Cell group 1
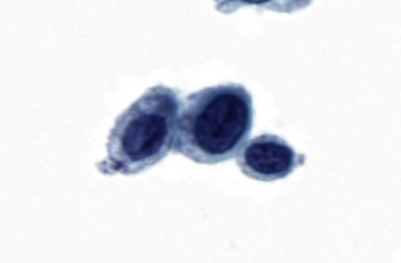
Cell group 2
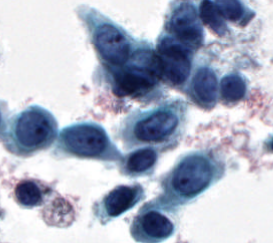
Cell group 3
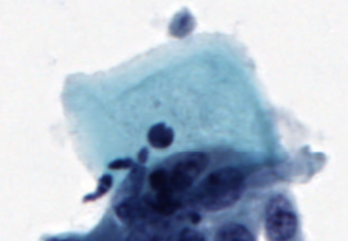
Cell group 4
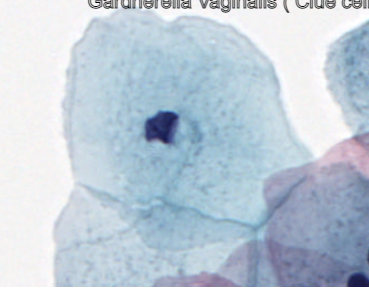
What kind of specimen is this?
Pap test, light microscopy.
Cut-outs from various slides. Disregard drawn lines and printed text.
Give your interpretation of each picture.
Cell group 1: high-grade squamous intraepithelial lesion (HSIL)
Cell group 2: squamous cell carcinoma (SCC)
Cell group 3: superficial squamous cell(s)
Cell group 4: intermediate squamous cell(s)